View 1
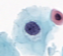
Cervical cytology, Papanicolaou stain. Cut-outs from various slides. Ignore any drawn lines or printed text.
ASC-US. Category: epithelial cell abnormality, squamous.
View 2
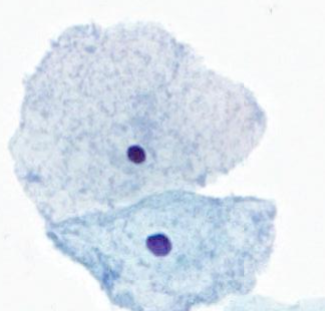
This shows Gardnerella vaginalis.
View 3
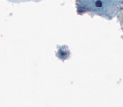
Trichomonas vaginalis.
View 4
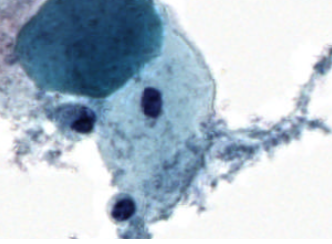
This shows Gardnerella vaginalis.